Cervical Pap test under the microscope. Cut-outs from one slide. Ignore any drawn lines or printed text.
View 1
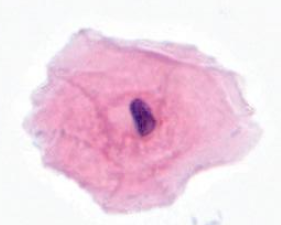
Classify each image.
The finding here is superficial squamous cell(s).
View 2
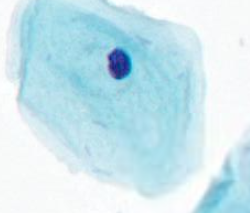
Interpretation: superficial squamous cell(s).
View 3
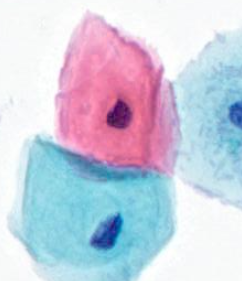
The finding here is superficial squamous cell(s).
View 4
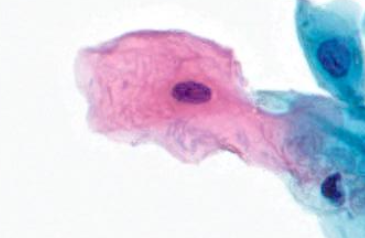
Read as superficial squamous cell(s).